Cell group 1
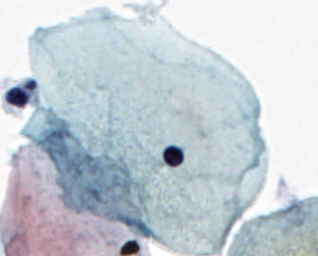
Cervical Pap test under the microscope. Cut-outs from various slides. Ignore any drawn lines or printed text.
Seen here: superficial squamous cell(s) (category: normal cellular component).
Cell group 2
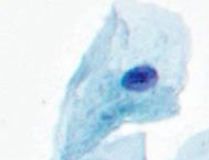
Read as intermediate squamous cell(s).
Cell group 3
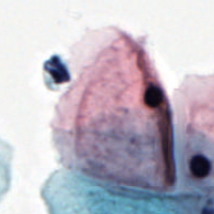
This shows superficial squamous cell(s).
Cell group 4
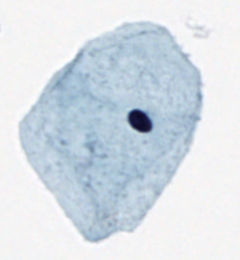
Seen here: superficial squamous cell(s) (category: normal cellular component).
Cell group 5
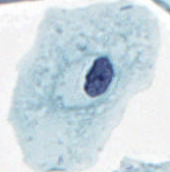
Intermediate squamous cell(s). Category: normal cellular component.